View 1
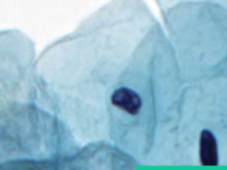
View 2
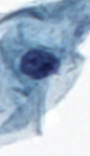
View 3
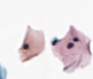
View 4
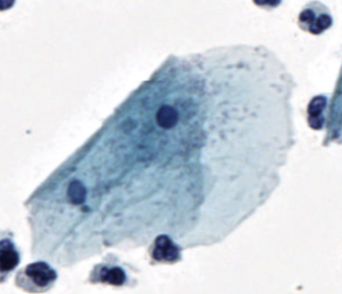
Gynecologic cytology (Pap test).
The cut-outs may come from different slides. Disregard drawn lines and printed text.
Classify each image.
View 1: intermediate squamous cell(s)
View 2: intermediate squamous cell(s)
View 3: superficial squamous cell(s)
View 4: superficial squamous cell(s)